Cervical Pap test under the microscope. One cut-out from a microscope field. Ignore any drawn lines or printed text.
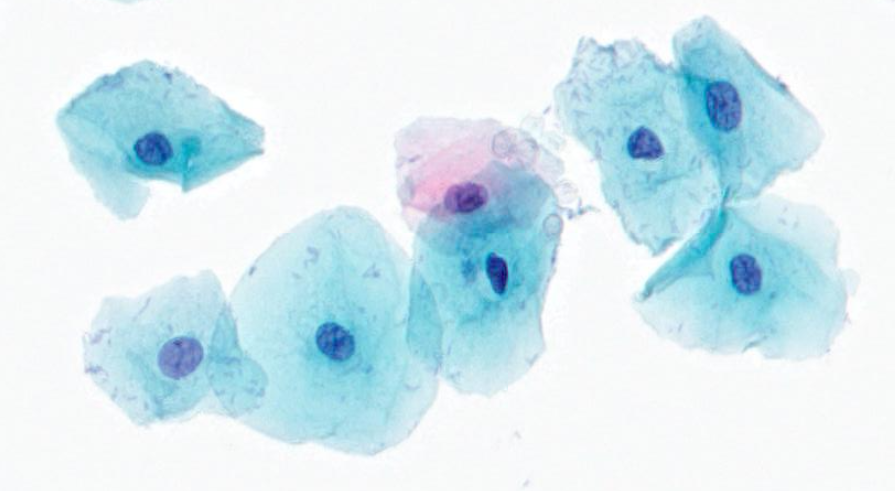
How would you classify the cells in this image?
The finding here is intermediate squamous cell(s).